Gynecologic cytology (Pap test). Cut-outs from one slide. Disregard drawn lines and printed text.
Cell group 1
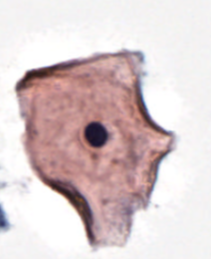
Superficial squamous cell(s). Category: normal cellular component.
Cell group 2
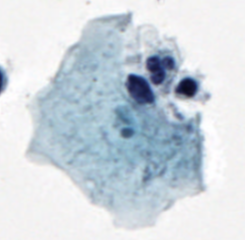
Interpretation: superficial squamous cell(s).
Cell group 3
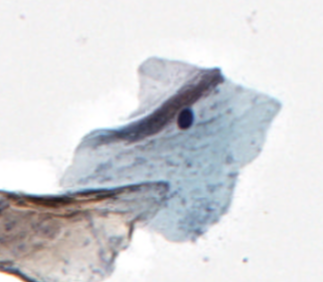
Read as superficial squamous cell(s).
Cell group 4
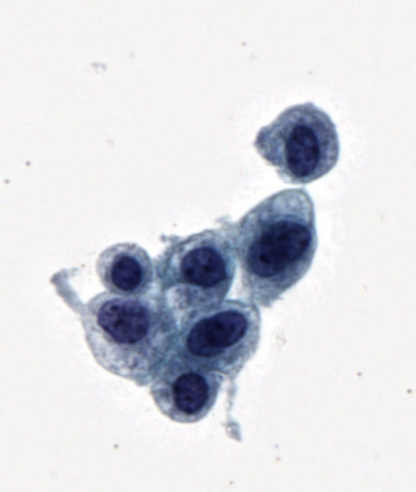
Interpretation: ASC-H.
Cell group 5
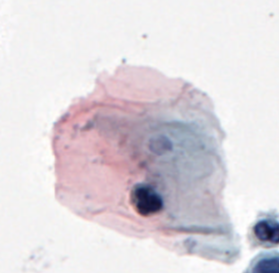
Superficial squamous cell(s). Category: normal cellular component.
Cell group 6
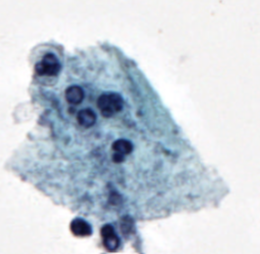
Read as shift in flora suggestive of bacterial vaginosis.
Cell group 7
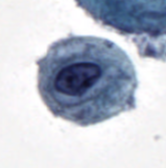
Read as parabasal cell(s).
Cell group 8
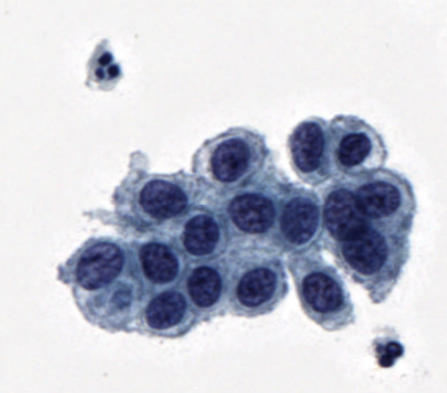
ASC-H. Category: epithelial cell abnormality, squamous.